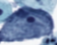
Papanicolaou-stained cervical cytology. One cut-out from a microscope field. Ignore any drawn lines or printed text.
Interpretation: Gardnerella vaginalis (shift in flora suggestive of bacterial vaginosis).